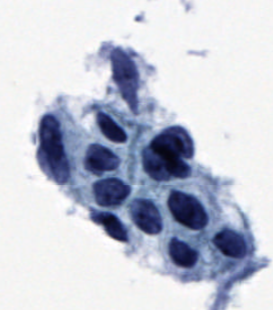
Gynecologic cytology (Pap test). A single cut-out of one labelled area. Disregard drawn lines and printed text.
{"finding": "ASC-H", "category": "epithelial cell abnormality, squamous"}